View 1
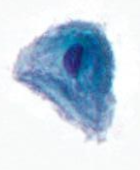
Papanicolaou-stained cervical cytology.
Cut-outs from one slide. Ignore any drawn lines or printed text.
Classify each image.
Seen here: Gardnerella vaginalis (category: organism).
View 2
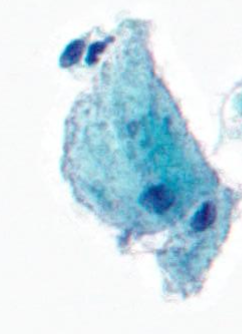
Seen here: Gardnerella vaginalis (category: organism).
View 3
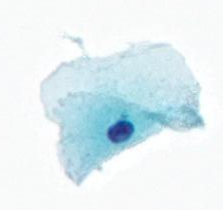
Intermediate squamous cell(s).
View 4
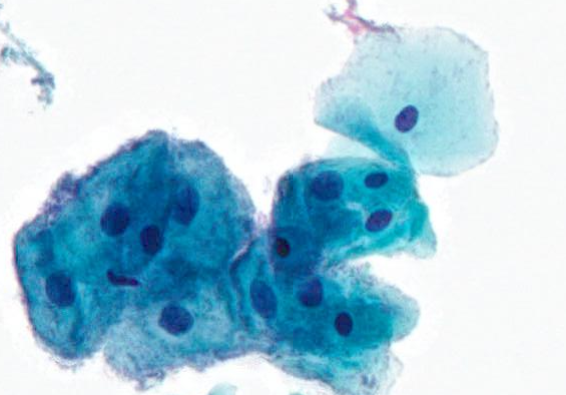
This shows intermediate squamous cell(s).
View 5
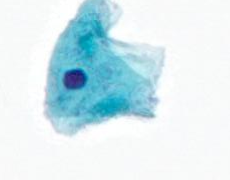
Intermediate squamous cell(s).